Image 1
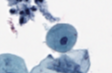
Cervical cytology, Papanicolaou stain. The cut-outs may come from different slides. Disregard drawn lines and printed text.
{"finding": "squamous metaplasia", "category": "non-neoplastic finding"}
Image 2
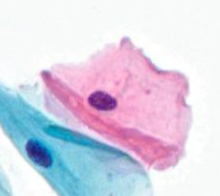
{"finding": "superficial squamous cell(s)", "category": "normal cellular component"}
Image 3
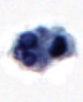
{"finding": "neutrophil(s)"}
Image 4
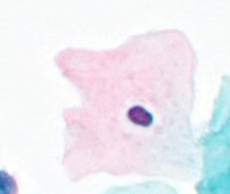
{"finding": "superficial squamous cell(s)", "category": "normal cellular component"}